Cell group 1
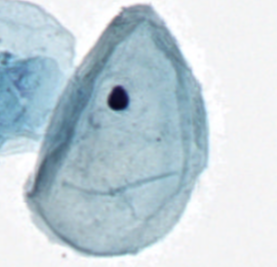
Cervical Pap test under the microscope.
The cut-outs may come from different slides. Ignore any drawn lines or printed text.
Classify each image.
This shows superficial squamous cell(s).
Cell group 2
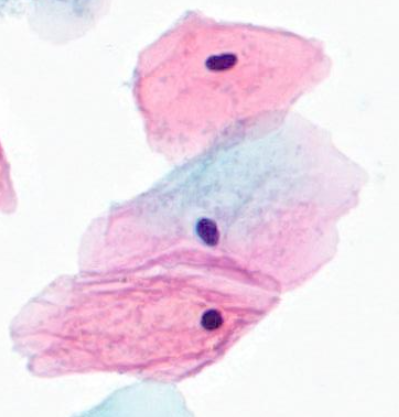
This shows superficial squamous cell(s).
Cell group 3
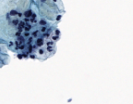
This shows neutrophil(s).
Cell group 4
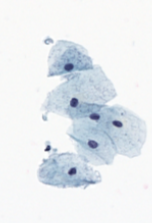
This shows intermediate squamous cell(s).